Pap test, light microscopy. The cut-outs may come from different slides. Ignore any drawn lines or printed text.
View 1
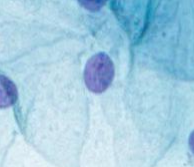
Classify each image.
The finding here is intermediate squamous cell(s).
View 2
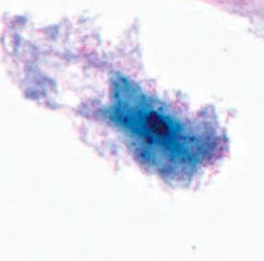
Read as Gardnerella vaginalis (shift in flora suggestive of bacterial vaginosis).
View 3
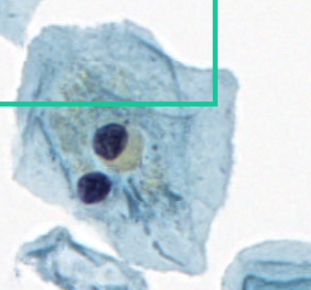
This shows intermediate squamous cell(s).
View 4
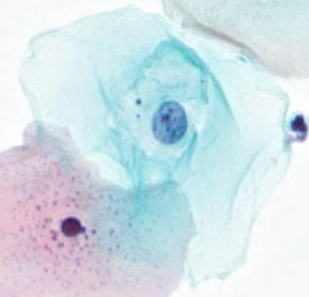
This shows ASC-US.
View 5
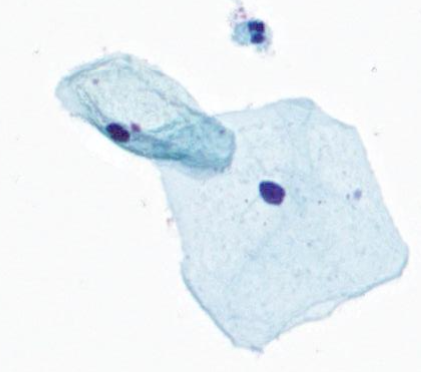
This shows superficial squamous cell(s).